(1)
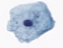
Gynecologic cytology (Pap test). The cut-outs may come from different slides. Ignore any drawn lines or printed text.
Finding: intermediate squamous cell(s)
Category: normal cellular component
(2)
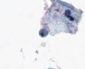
Finding: Trichomonas vaginalis
Category: organism
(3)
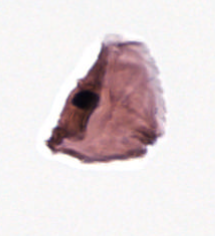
Finding: superficial squamous cell(s)
Category: normal cellular component